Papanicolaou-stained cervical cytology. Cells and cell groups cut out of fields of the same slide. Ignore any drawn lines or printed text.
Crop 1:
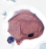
This shows superficial squamous cell(s).
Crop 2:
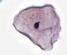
Interpretation: superficial squamous cell(s).
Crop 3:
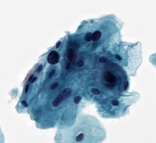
Seen here: low-grade squamous intraepithelial lesion (LSIL) (category: epithelial cell abnormality, squamous).
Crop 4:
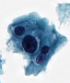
This shows low-grade squamous intraepithelial lesion (LSIL).
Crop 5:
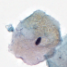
Superficial squamous cell(s).